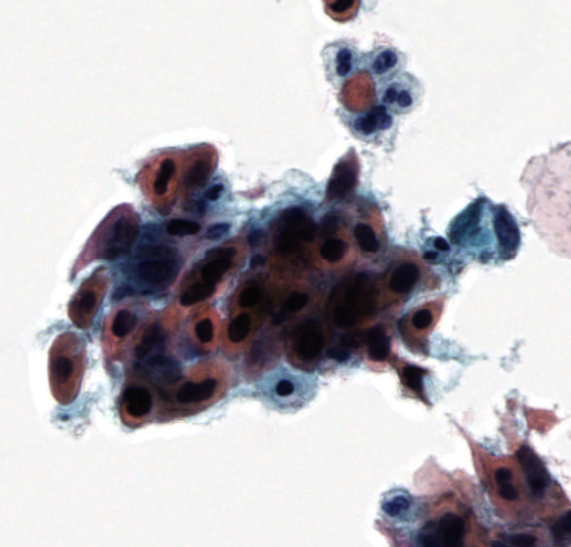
Gynecologic cytology (Pap test).
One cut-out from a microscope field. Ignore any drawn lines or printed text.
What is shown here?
This shows squamous cell carcinoma (SCC).